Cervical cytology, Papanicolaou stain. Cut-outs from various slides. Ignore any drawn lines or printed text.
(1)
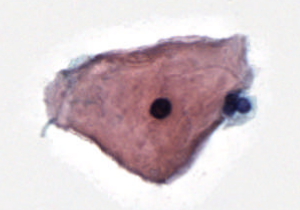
Finding: superficial squamous cell(s)
Category: normal cellular component
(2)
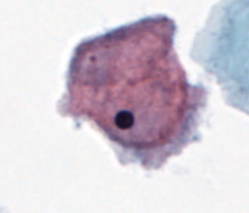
Finding: superficial squamous cell(s)
Category: normal cellular component
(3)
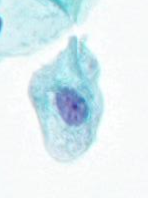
Finding: parabasal cell(s)
Category: normal cellular component
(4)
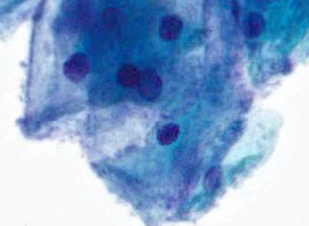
Finding: shift in flora suggestive of bacterial vaginosis
Category: organism
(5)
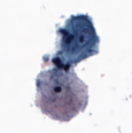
Finding: shift in flora suggestive of bacterial vaginosis
Category: organism
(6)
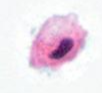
Finding: atypical squamous cells of undetermined significance (ASC-US)
Category: epithelial cell abnormality, squamous